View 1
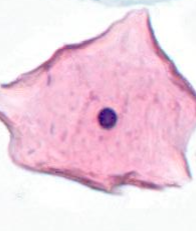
Pap test, light microscopy.
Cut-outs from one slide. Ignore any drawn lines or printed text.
{"finding": "superficial squamous cell(s)", "category": "normal cellular component"}
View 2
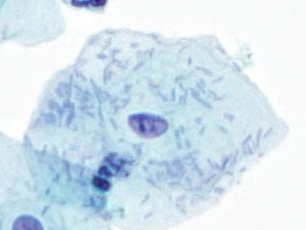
{"finding": "intermediate squamous cell(s)", "category": "normal cellular component"}
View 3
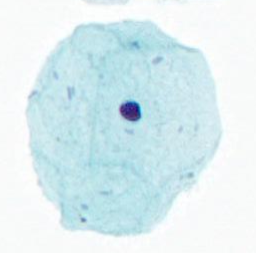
{"finding": "superficial squamous cell(s)", "category": "normal cellular component"}